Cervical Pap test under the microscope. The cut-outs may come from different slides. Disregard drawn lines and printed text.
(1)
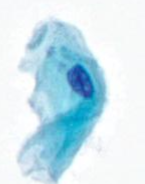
{"finding": "intermediate squamous cell(s)", "category": "normal cellular component"}
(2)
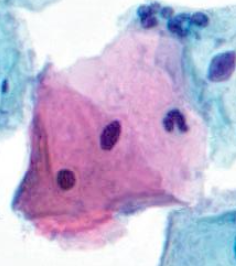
{"finding": "superficial squamous cell(s)", "category": "normal cellular component"}